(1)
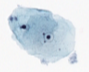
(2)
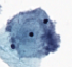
Gynecologic cytology (Pap test).
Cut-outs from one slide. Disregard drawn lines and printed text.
{"image_1": "superficial squamous cell(s)", "image_2": "Gardnerella vaginalis"}